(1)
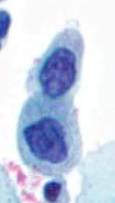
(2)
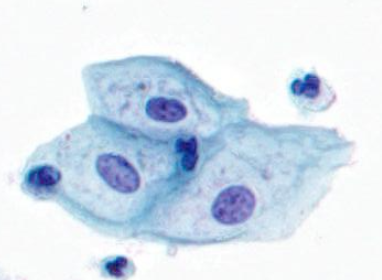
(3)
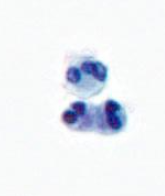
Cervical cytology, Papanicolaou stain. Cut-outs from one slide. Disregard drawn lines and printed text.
Image 1: atypical squamous cells, cannot exclude HSIL (ASC-H)
Image 2: intermediate squamous cell(s)
Image 3: neutrophil(s)